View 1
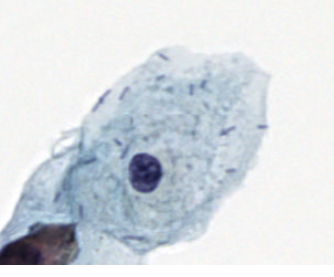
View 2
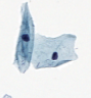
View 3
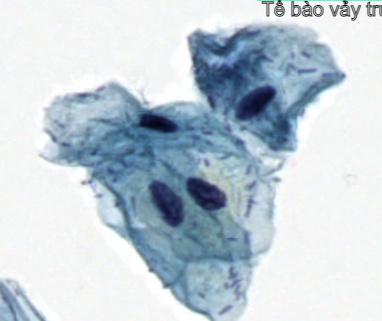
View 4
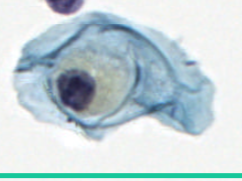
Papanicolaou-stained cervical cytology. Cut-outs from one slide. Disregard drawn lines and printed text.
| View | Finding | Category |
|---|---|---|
| 1 | intermediate squamous cell(s) | normal cellular component |
| 2 | intermediate squamous cell(s) | normal cellular component |
| 3 | intermediate squamous cell(s) | normal cellular component |
| 4 | intermediate squamous cell(s) | normal cellular component |